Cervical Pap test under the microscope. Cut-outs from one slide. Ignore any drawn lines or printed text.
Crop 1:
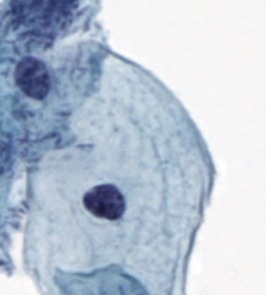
Intermediate squamous cell(s). Category: normal cellular component.
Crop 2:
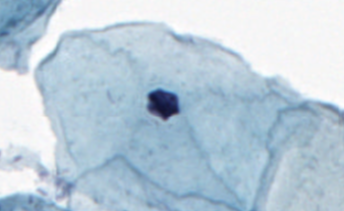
Read as superficial squamous cell(s).
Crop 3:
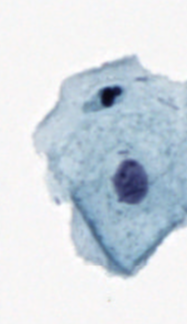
This shows intermediate squamous cell(s).
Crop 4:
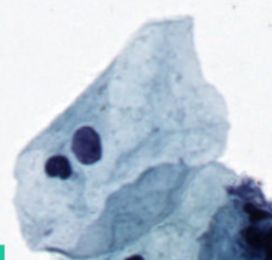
Intermediate squamous cell(s).
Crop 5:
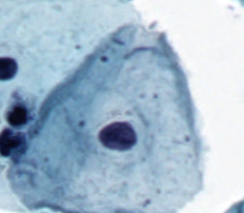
The finding here is intermediate squamous cell(s).
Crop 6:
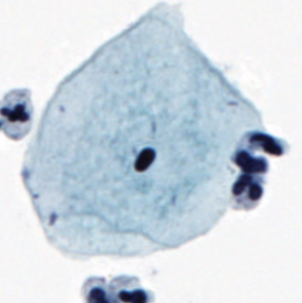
The finding here is superficial squamous cell(s).
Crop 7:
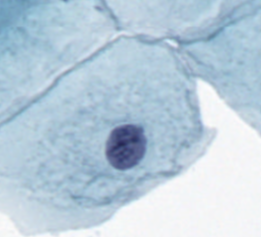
Read as intermediate squamous cell(s).
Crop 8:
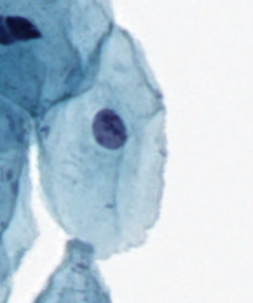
Seen here: intermediate squamous cell(s) (category: normal cellular component).